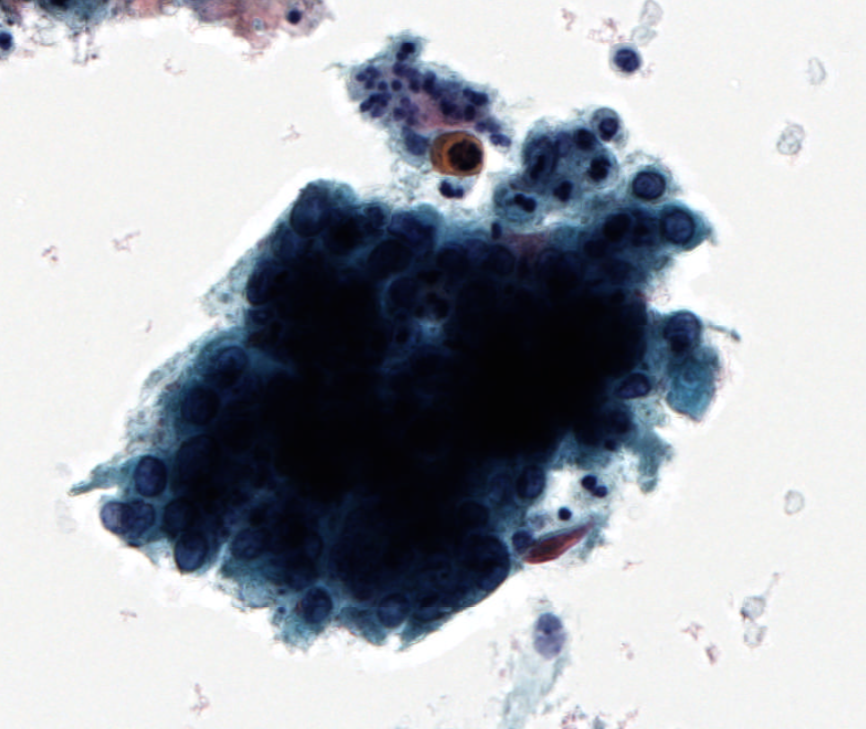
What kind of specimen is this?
Cervical cytology, Papanicolaou stain.
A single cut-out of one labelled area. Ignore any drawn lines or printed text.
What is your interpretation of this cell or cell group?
This shows HSIL.